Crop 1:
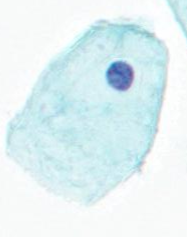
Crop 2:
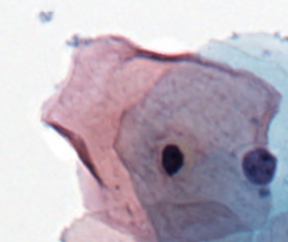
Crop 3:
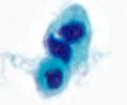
Pap test, light microscopy.
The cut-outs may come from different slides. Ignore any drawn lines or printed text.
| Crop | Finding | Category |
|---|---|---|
| 1 | intermediate squamous cell(s) | normal cellular component |
| 2 | superficial squamous cell(s) | normal cellular component |
| 3 | atypical squamous cells, cannot exclude HSIL (ASC-H) | epithelial cell abnormality, squamous |